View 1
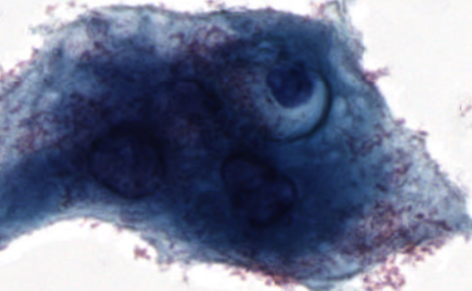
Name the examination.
Cervical Pap test under the microscope.
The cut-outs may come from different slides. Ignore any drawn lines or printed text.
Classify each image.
HSV-infected cell(s).
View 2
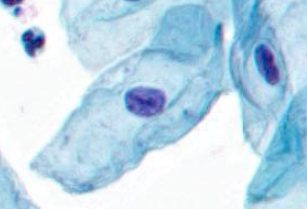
Intermediate squamous cell(s). Category: normal cellular component.
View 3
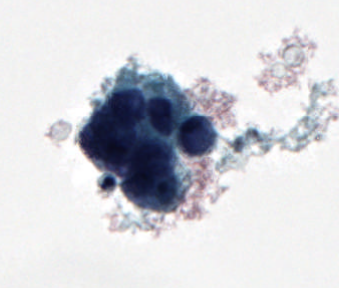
This shows atypical glandular cells, NOS.
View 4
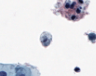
Read as Trichomonas vaginalis.
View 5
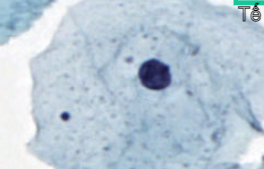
Seen here: intermediate squamous cell(s) (category: normal cellular component).
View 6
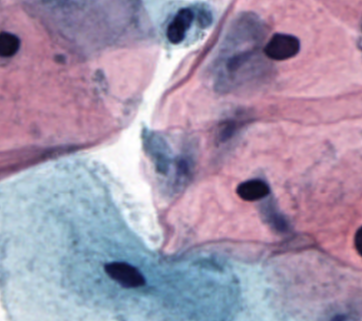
Seen here: Trichomonas vaginalis (category: organism).